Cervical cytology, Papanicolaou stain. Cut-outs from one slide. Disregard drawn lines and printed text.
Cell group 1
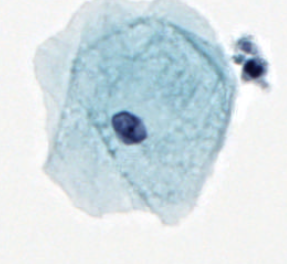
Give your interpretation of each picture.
Intermediate squamous cell(s). Category: normal cellular component.
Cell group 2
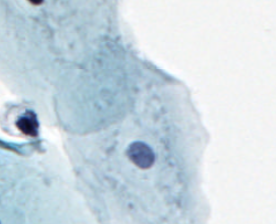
Intermediate squamous cell(s).
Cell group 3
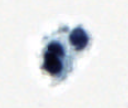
This shows neutrophil(s).